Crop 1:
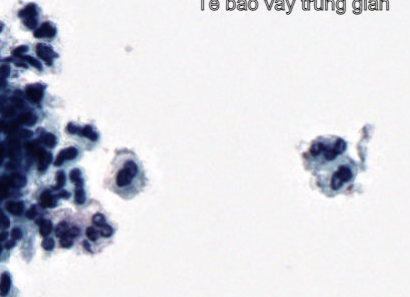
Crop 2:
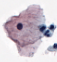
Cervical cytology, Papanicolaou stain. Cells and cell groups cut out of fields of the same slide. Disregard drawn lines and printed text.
Crop 1: neutrophil(s)
Crop 2: superficial squamous cell(s)